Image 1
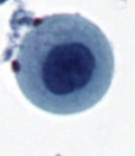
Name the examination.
Gynecologic cytology (Pap test).
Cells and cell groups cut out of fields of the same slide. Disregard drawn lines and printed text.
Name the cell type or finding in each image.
Squamous cell(s) with repair. Category: non-neoplastic finding.
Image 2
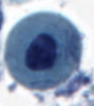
Parabasal cell(s).
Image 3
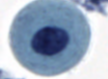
The finding here is parabasal cell(s).
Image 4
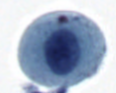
The finding here is parabasal cell(s).